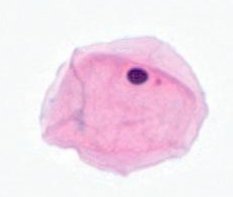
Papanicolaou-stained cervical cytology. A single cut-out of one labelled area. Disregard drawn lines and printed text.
Read as superficial squamous cell(s).